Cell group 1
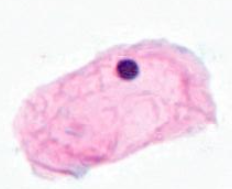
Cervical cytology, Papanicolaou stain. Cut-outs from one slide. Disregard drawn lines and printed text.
Read as superficial squamous cell(s).
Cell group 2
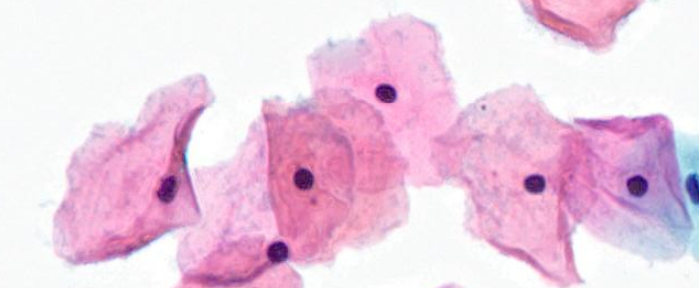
Superficial squamous cell(s).
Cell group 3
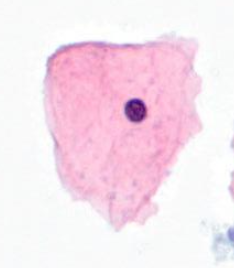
Superficial squamous cell(s).
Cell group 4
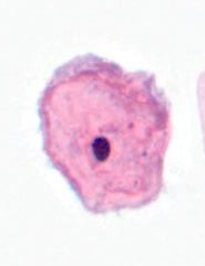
Superficial squamous cell(s).
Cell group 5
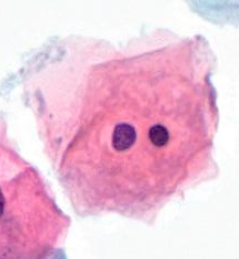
The finding here is superficial squamous cell(s).
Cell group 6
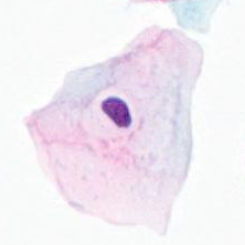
This shows superficial squamous cell(s).